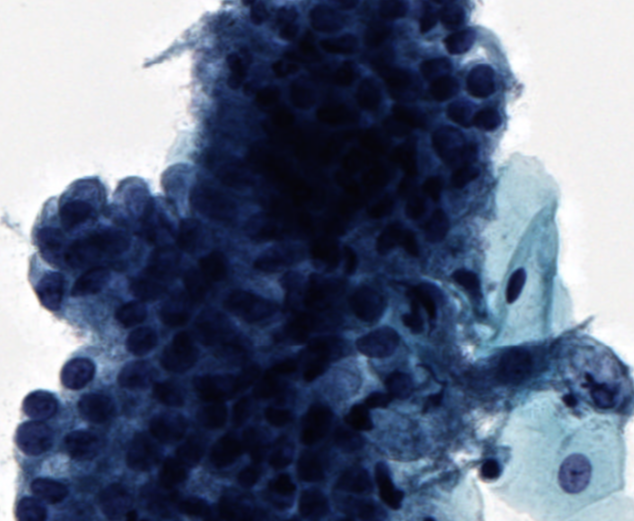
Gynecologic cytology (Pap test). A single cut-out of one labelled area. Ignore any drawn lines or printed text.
Endocervical cell(s). Category: normal cellular component.